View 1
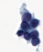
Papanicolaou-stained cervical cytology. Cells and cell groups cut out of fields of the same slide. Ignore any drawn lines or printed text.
Finding: atypical squamous cells, cannot exclude HSIL (ASC-H)
Category: epithelial cell abnormality, squamous
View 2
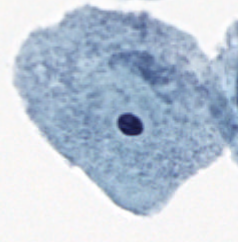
Finding: superficial squamous cell(s)
Category: normal cellular component